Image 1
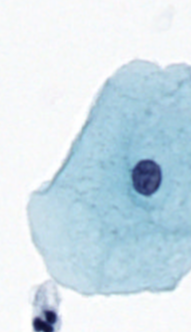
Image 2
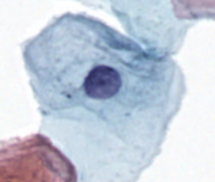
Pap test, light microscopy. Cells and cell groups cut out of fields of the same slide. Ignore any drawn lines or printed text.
Image 1: intermediate squamous cell(s)
Image 2: intermediate squamous cell(s)